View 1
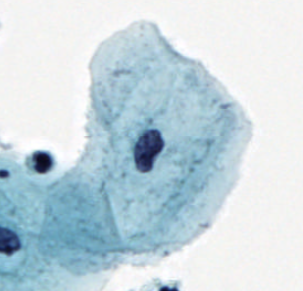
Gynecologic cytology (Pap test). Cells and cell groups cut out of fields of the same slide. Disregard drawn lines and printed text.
Intermediate squamous cell(s). Category: normal cellular component.
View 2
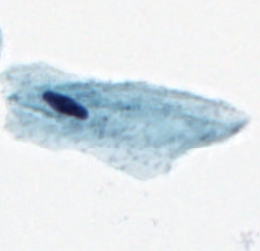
Superficial squamous cell(s). Category: normal cellular component.
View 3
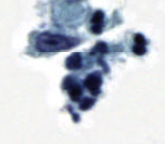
This shows neutrophil(s).